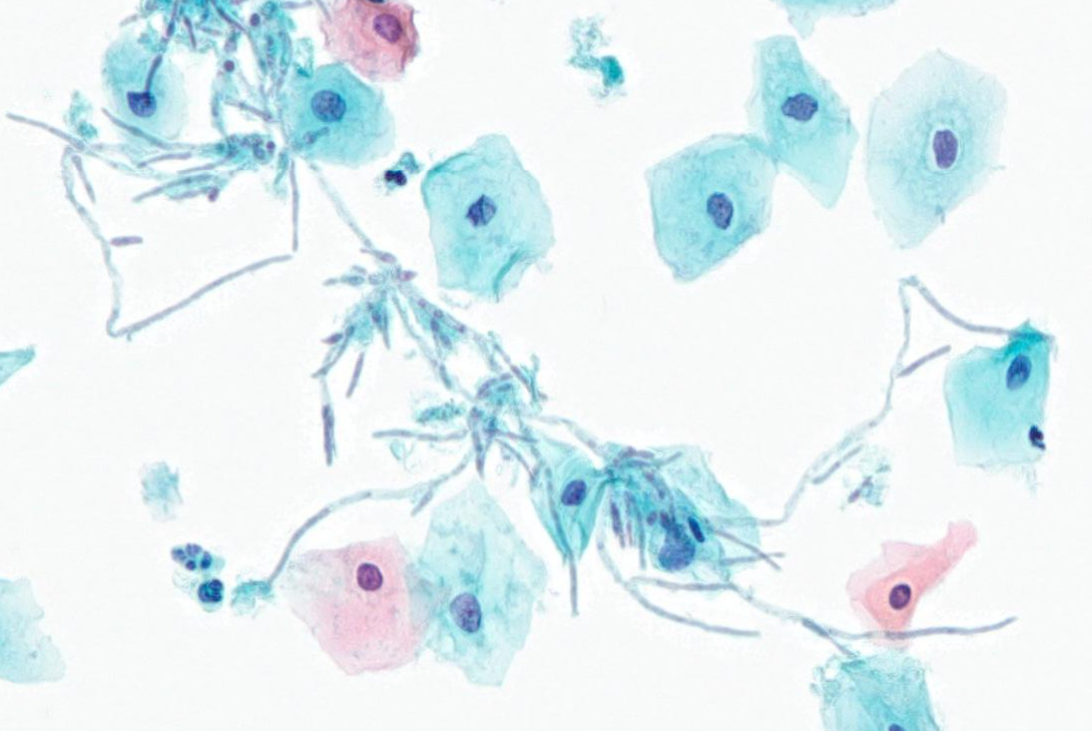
Pap test, light microscopy.
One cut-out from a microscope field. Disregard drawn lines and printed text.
Fungal organisms morphologically consistent with Candida spp.